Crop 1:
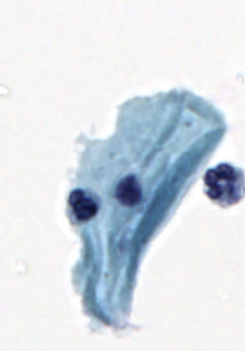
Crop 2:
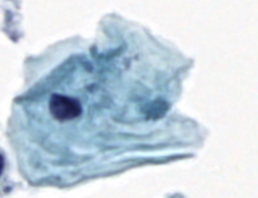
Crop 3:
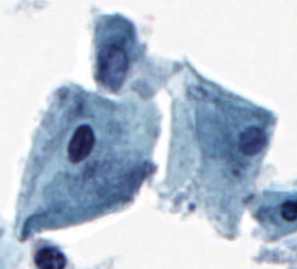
Gynecologic cytology (Pap test).
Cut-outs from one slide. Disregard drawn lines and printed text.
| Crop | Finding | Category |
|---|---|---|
| 1 | superficial squamous cell(s) | normal cellular component |
| 2 | intermediate squamous cell(s) | normal cellular component |
| 3 | intermediate squamous cell(s) | normal cellular component |